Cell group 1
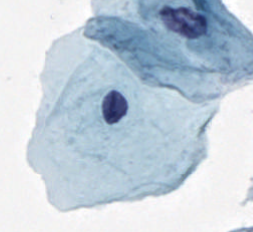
Cervical Pap test under the microscope.
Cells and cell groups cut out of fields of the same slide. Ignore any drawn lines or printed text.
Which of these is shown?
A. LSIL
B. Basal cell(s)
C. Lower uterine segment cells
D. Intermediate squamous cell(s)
D. Intermediate squamous cell(s)
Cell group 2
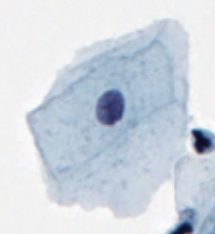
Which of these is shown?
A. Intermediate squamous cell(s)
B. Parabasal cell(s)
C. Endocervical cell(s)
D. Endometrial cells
A. Intermediate squamous cell(s)
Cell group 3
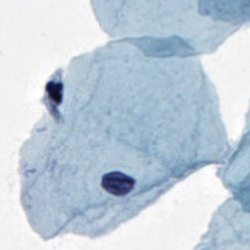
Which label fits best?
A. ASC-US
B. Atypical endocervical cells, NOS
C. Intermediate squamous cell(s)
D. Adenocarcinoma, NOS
C. Intermediate squamous cell(s)